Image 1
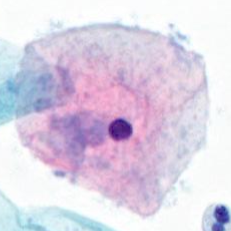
Pap test, light microscopy.
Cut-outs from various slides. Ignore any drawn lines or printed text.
{"finding": "superficial squamous cell(s)", "category": "normal cellular component"}
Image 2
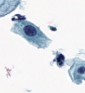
{"finding": "ASC-US", "category": "epithelial cell abnormality, squamous"}
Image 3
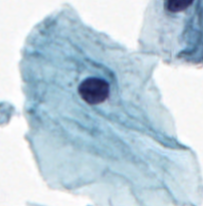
{"finding": "intermediate squamous cell(s)", "category": "normal cellular component"}
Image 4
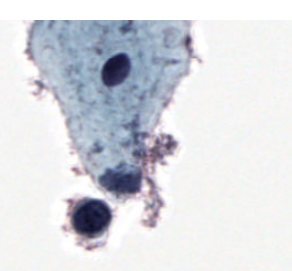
{"finding": "intermediate squamous cell(s)", "category": "normal cellular component"}
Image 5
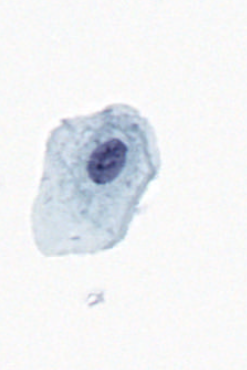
{"finding": "intermediate squamous cell(s)", "category": "normal cellular component"}
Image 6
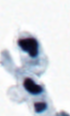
{"finding": "neutrophil(s)"}